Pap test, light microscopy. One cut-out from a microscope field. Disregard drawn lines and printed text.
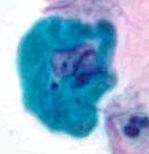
Seen here: HSV-infected cell(s) (category: organism).